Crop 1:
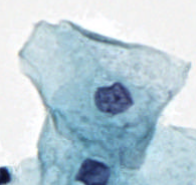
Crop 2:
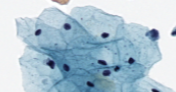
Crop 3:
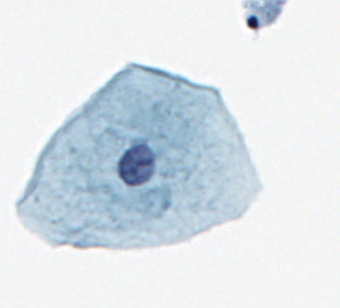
Gynecologic cytology (Pap test).
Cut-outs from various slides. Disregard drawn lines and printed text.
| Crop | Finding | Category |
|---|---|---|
| 1 | intermediate squamous cell(s) | normal cellular component |
| 2 | intermediate squamous cell(s) | normal cellular component |
| 3 | intermediate squamous cell(s) | normal cellular component |